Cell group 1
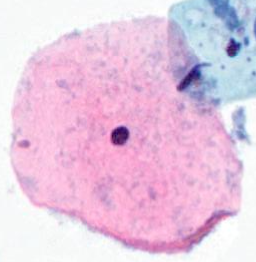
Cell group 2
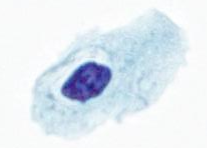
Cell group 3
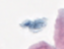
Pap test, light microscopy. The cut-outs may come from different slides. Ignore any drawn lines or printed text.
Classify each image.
Cell group 1: superficial squamous cell(s)
Cell group 2: LSIL
Cell group 3: Trichomonas vaginalis